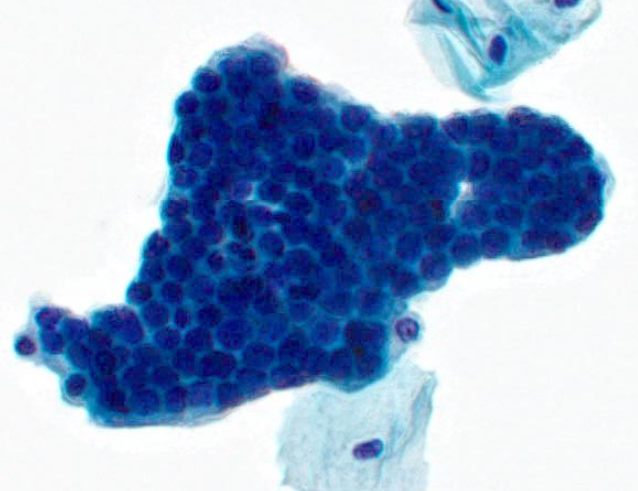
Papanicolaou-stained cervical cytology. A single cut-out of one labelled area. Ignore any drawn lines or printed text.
Seen here: endocervical glandular cell(s) (category: normal cellular component).